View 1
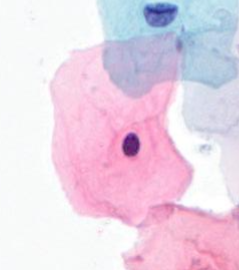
Cervical cytology, Papanicolaou stain.
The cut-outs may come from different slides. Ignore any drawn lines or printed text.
Finding: superficial squamous cell(s)
Category: normal cellular component
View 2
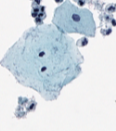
Finding: superficial squamous cell(s)
Category: normal cellular component
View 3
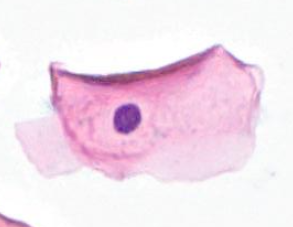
Finding: intermediate squamous cell(s)
Category: normal cellular component
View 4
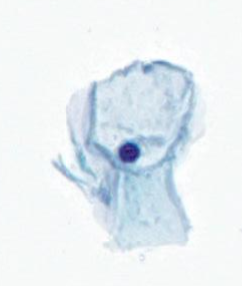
Finding: superficial squamous cell(s)
Category: normal cellular component
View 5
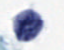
Finding: lymphocyte(s)